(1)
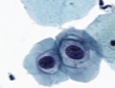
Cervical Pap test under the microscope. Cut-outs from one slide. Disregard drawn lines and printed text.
Seen here: low-grade squamous intraepithelial lesion (LSIL) (category: epithelial cell abnormality, squamous).
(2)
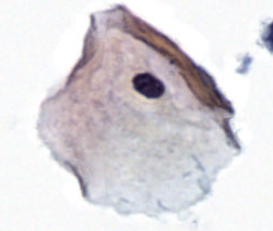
Read as superficial squamous cell(s).
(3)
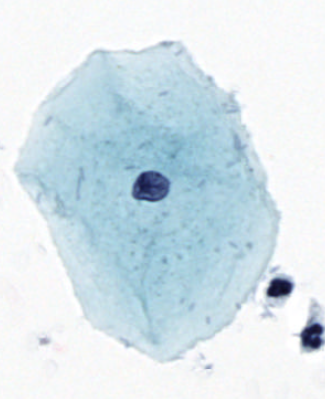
This shows intermediate squamous cell(s).
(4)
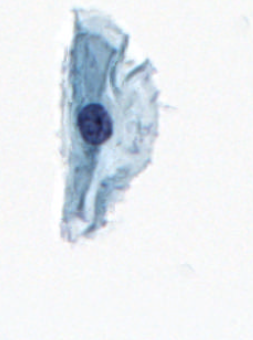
Seen here: intermediate squamous cell(s) (category: normal cellular component).
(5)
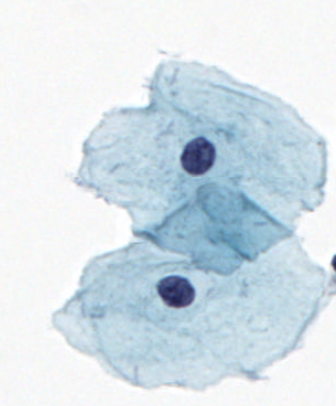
Read as intermediate squamous cell(s).
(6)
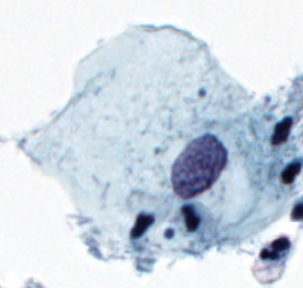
ASC-US. Category: epithelial cell abnormality, squamous.